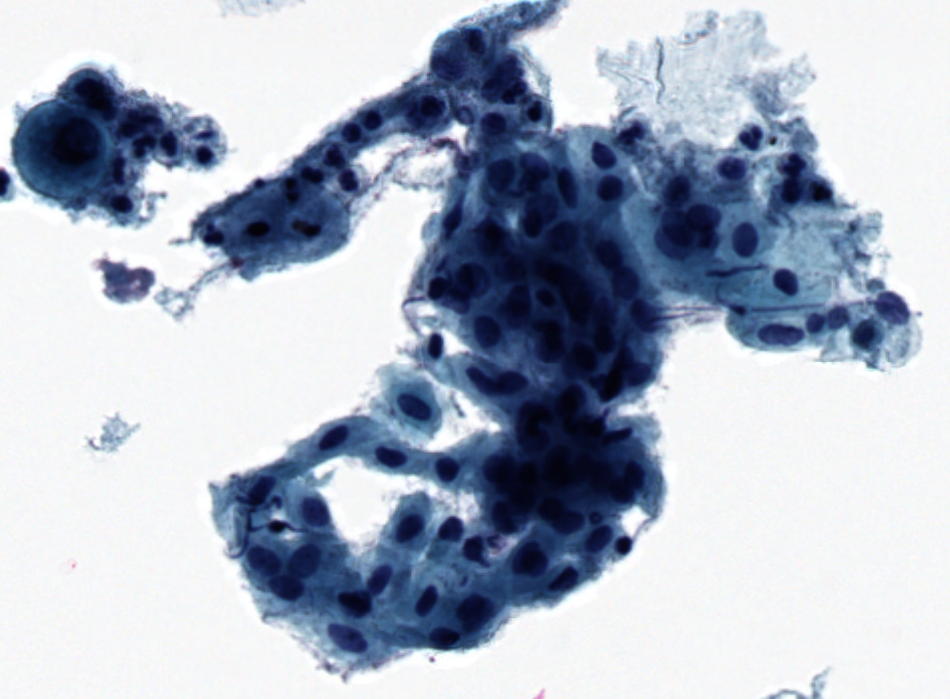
Pap test, light microscopy.
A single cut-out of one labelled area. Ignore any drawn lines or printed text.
Seen here: parabasal cell(s) (category: normal cellular component).